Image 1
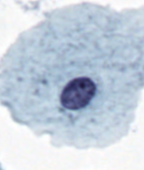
Cervical Pap test under the microscope.
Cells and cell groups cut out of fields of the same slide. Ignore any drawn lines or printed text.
Finding: intermediate squamous cell(s)
Category: normal cellular component
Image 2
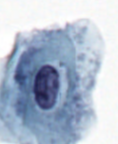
Finding: intermediate squamous cell(s)
Category: normal cellular component
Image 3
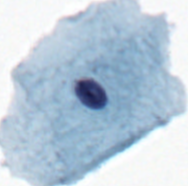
Finding: superficial squamous cell(s)
Category: normal cellular component
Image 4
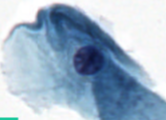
Finding: intermediate squamous cell(s)
Category: normal cellular component
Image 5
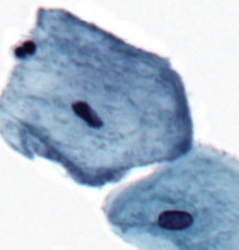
Finding: intermediate squamous cell(s)
Category: normal cellular component